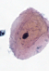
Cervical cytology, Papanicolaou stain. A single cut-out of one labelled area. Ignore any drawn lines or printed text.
{"finding": "superficial squamous cell(s)", "category": "normal cellular component"}